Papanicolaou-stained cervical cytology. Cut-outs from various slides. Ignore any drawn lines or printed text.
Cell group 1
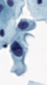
HSIL.
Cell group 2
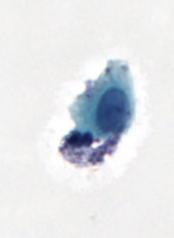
Seen here: parabasal cell(s) (category: normal cellular component).